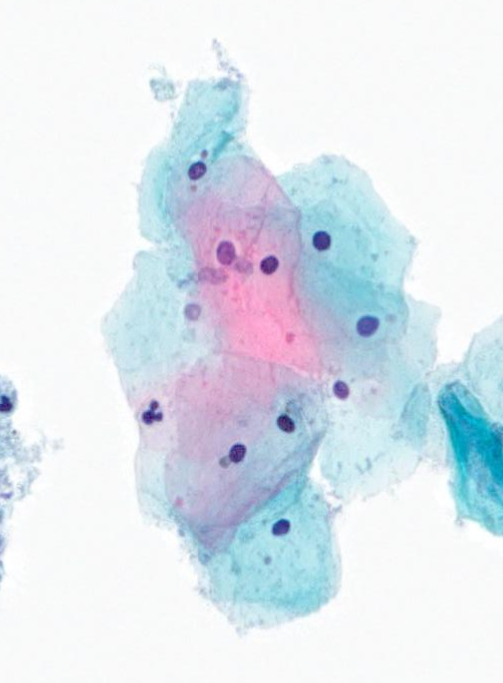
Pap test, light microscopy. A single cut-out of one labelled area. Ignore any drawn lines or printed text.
Read as superficial squamous cell(s).